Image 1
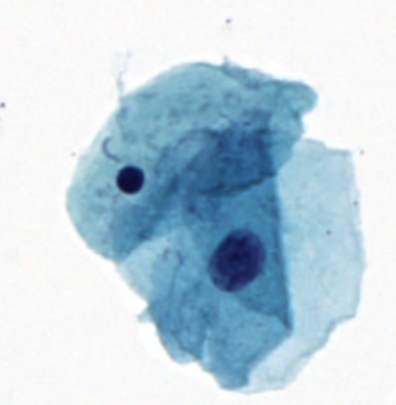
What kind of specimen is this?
Pap test, light microscopy.
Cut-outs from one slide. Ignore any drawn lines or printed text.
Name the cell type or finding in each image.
The finding here is intermediate squamous cell(s).
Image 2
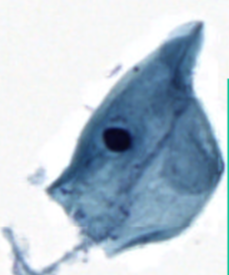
This shows superficial squamous cell(s).
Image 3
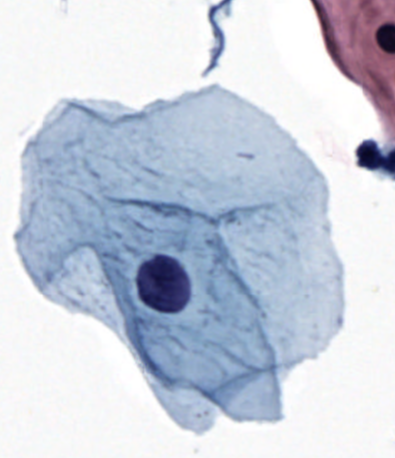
Interpretation: intermediate squamous cell(s).
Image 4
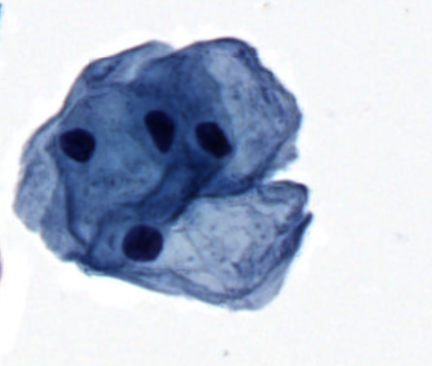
Interpretation: superficial squamous cell(s).
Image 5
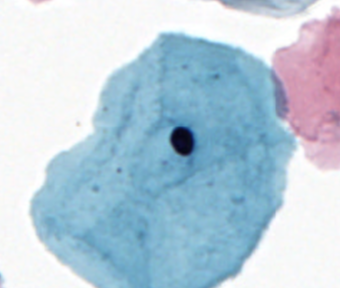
Superficial squamous cell(s). Category: normal cellular component.